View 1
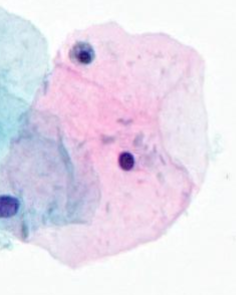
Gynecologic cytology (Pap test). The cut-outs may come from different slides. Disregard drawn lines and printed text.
Finding: superficial squamous cell(s)
Category: normal cellular component
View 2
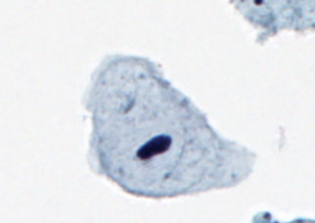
Finding: superficial squamous cell(s)
Category: normal cellular component